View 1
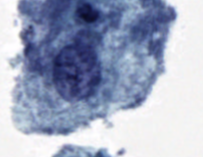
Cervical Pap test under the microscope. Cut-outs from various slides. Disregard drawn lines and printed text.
Interpretation: LSIL.
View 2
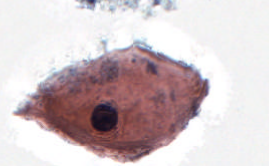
Intermediate squamous cell(s). Category: normal cellular component.
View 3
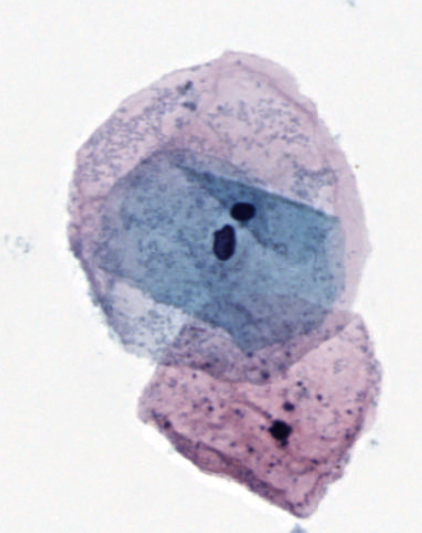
Superficial squamous cell(s). Category: normal cellular component.
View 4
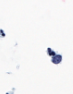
This shows neutrophil(s).
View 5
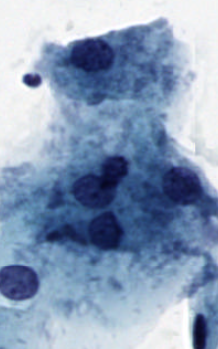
This shows intermediate squamous cell(s).